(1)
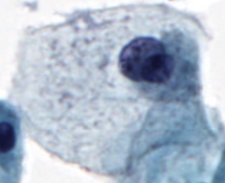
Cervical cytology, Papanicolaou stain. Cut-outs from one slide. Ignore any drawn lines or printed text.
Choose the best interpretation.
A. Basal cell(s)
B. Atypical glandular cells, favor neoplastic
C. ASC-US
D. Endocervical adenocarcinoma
C. ASC-US
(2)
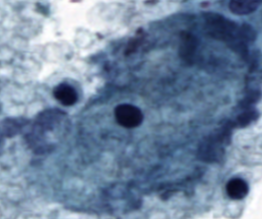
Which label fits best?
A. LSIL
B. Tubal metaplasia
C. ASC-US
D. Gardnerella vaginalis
D. Gardnerella vaginalis
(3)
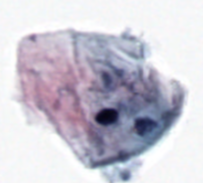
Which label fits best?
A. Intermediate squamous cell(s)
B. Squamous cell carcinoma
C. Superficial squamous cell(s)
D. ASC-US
C. Superficial squamous cell(s)